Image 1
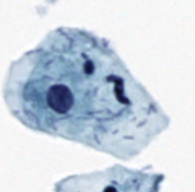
Gynecologic cytology (Pap test).
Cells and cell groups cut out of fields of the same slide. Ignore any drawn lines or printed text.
Finding: intermediate squamous cell(s)
Category: normal cellular component
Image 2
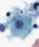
Finding: squamous metaplasia
Category: non-neoplastic finding
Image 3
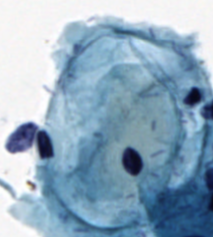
Finding: superficial squamous cell(s)
Category: normal cellular component
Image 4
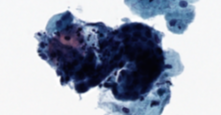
Finding: lower uterine segment cells
Category: normal cellular component
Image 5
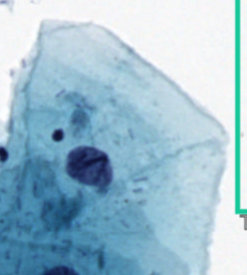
Finding: intermediate squamous cell(s)
Category: normal cellular component
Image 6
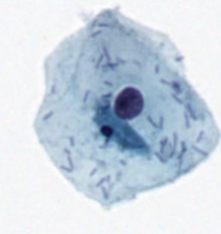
Finding: intermediate squamous cell(s)
Category: normal cellular component
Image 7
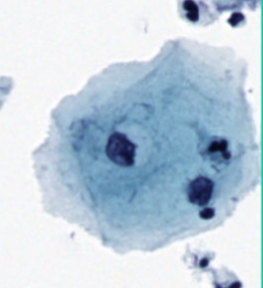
Finding: intermediate squamous cell(s)
Category: normal cellular component
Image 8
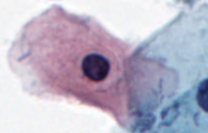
Finding: intermediate squamous cell(s)
Category: normal cellular component